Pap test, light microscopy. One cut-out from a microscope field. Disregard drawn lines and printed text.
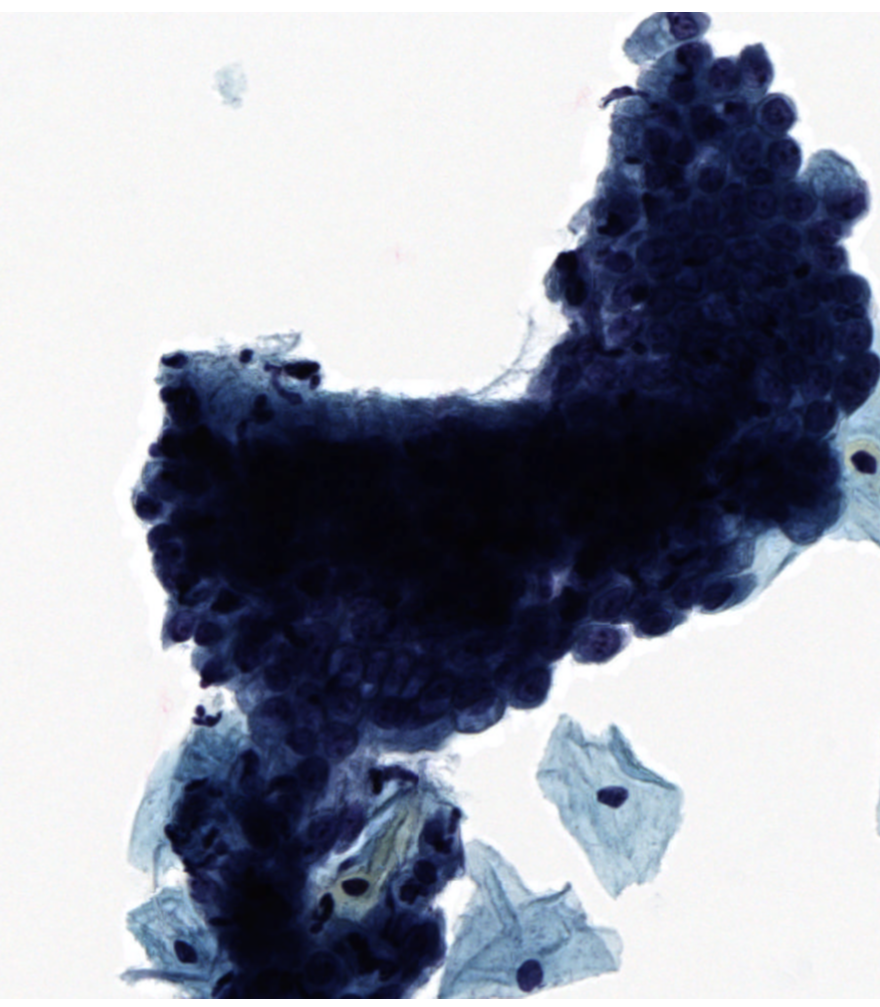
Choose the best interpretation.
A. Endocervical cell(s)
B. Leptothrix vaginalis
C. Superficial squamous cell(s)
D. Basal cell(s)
A. Endocervical cell(s)